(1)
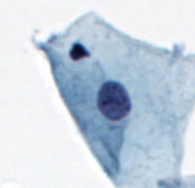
Gynecologic cytology (Pap test).
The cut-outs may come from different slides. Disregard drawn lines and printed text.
Read as intermediate squamous cell(s).
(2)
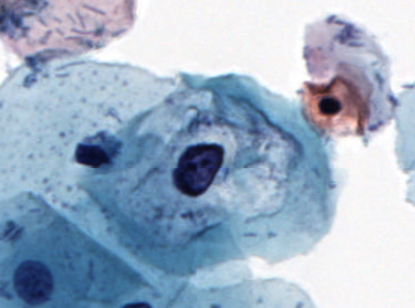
Seen here: LSIL (category: epithelial cell abnormality, squamous).
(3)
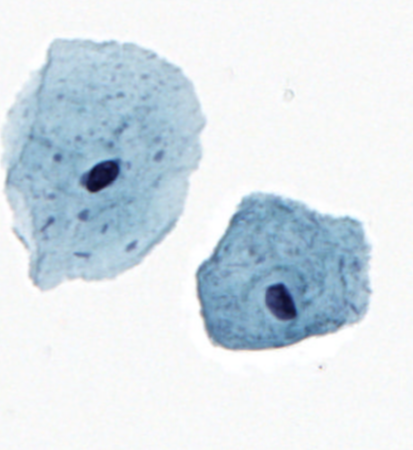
Interpretation: intermediate squamous cell(s).